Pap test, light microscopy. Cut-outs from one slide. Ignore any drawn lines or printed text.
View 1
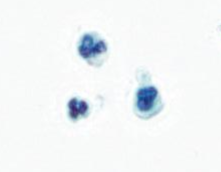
Finding: polymorphonuclear neutrophil(s)
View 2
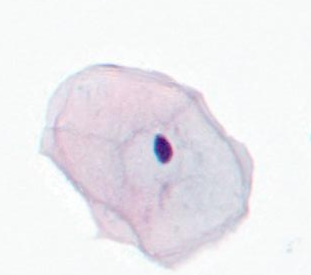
Finding: superficial squamous cell(s)
Category: normal cellular component
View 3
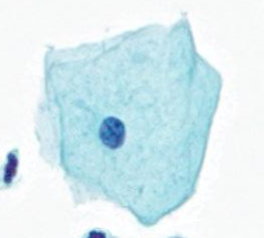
Finding: intermediate squamous cell(s)
Category: normal cellular component